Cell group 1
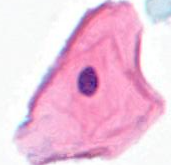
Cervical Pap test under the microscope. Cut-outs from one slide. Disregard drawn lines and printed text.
{"finding": "superficial squamous cell(s)", "category": "normal cellular component"}
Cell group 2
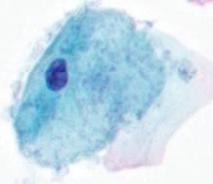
{"finding": "intermediate squamous cell(s)", "category": "normal cellular component"}
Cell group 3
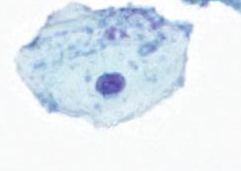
{"finding": "intermediate squamous cell(s)", "category": "normal cellular component"}
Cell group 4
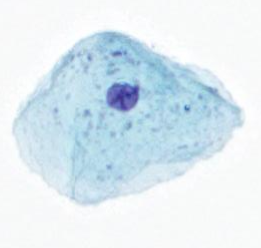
{"finding": "intermediate squamous cell(s)", "category": "normal cellular component"}
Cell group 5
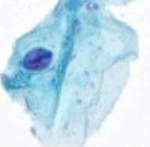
{"finding": "intermediate squamous cell(s)", "category": "normal cellular component"}